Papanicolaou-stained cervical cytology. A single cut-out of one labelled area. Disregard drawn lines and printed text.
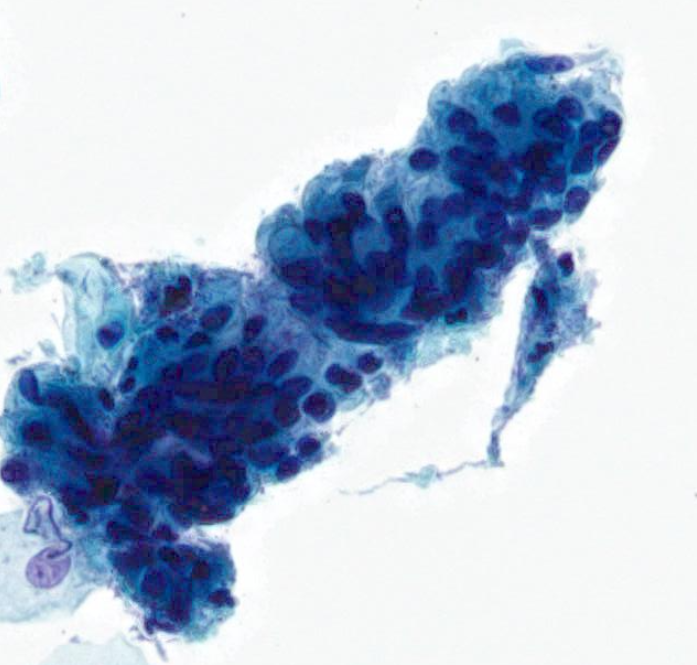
Finding: endocervical glandular cell(s)
Category: normal cellular component